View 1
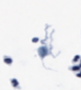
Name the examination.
Cervical Pap test under the microscope.
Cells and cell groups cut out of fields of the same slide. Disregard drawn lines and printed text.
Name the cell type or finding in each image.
Seen here: Trichomonas vaginalis (category: organism).
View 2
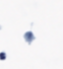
This shows Trichomonas vaginalis.
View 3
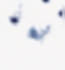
The finding here is Trichomonas vaginalis.
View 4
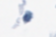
Seen here: Trichomonas vaginalis (category: organism).
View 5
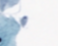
This shows Trichomonas vaginalis.